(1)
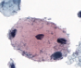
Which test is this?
Pap test, light microscopy.
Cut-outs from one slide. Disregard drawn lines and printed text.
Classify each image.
Superficial squamous cell(s).
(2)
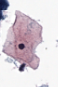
The finding here is superficial squamous cell(s).
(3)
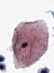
This shows superficial squamous cell(s).
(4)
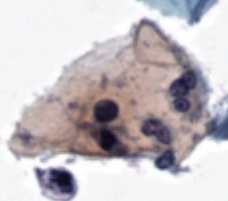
Read as superficial squamous cell(s).
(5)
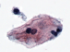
The finding here is superficial squamous cell(s).